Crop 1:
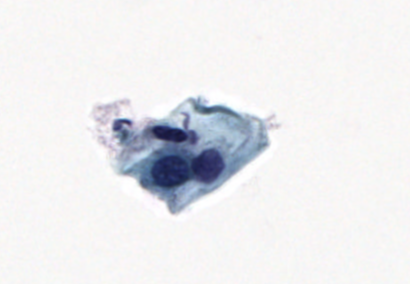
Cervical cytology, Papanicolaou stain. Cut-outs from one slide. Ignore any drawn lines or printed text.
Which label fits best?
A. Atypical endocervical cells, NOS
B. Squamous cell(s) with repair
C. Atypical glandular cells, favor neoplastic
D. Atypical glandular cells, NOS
B. Squamous cell(s) with repair
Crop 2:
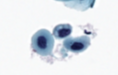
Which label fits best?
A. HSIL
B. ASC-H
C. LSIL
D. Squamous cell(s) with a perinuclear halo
A. HSIL
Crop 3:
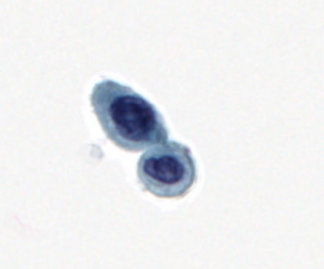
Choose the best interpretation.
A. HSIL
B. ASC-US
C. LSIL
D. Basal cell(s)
A. HSIL